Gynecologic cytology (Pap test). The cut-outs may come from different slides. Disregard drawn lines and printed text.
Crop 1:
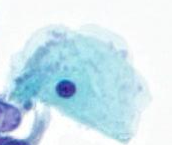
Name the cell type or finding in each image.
Intermediate squamous cell(s).
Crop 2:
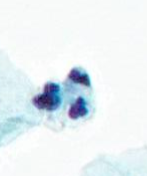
This shows neutrophil(s).
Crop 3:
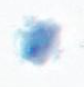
Trichomonas vaginalis. Category: organism.
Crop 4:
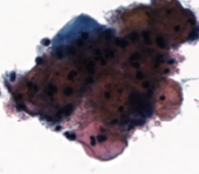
Shift in flora suggestive of bacterial vaginosis.
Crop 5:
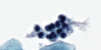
Read as neutrophil(s).
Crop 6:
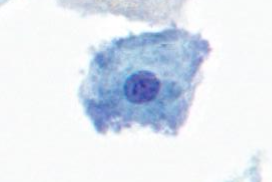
Seen here: shift in flora suggestive of bacterial vaginosis (category: organism).